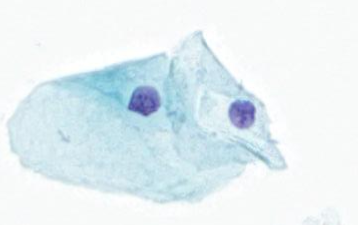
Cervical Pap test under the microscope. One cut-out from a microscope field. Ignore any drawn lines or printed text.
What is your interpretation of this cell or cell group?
Intermediate squamous cell(s). Category: normal cellular component.